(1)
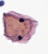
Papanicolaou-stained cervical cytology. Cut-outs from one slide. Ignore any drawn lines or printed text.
Finding: superficial squamous cell(s)
Category: normal cellular component
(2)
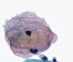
Finding: superficial squamous cell(s)
Category: normal cellular component
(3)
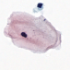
Finding: superficial squamous cell(s)
Category: normal cellular component
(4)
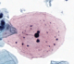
Finding: superficial squamous cell(s)
Category: normal cellular component